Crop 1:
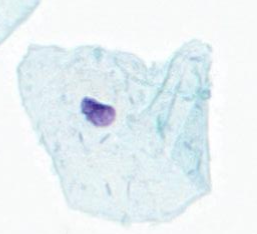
Cervical cytology, Papanicolaou stain.
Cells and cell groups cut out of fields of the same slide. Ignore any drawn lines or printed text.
Seen here: intermediate squamous cell(s) (category: normal cellular component).
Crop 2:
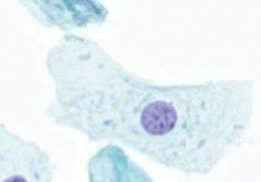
Seen here: intermediate squamous cell(s) (category: normal cellular component).
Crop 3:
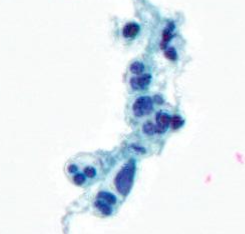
This shows neutrophil(s).
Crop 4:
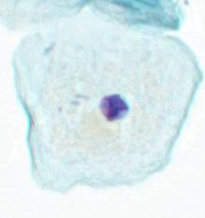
Seen here: intermediate squamous cell(s) (category: normal cellular component).
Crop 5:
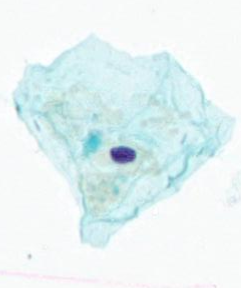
Seen here: superficial squamous cell(s) (category: normal cellular component).
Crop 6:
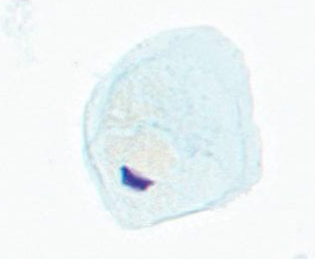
The finding here is superficial squamous cell(s).